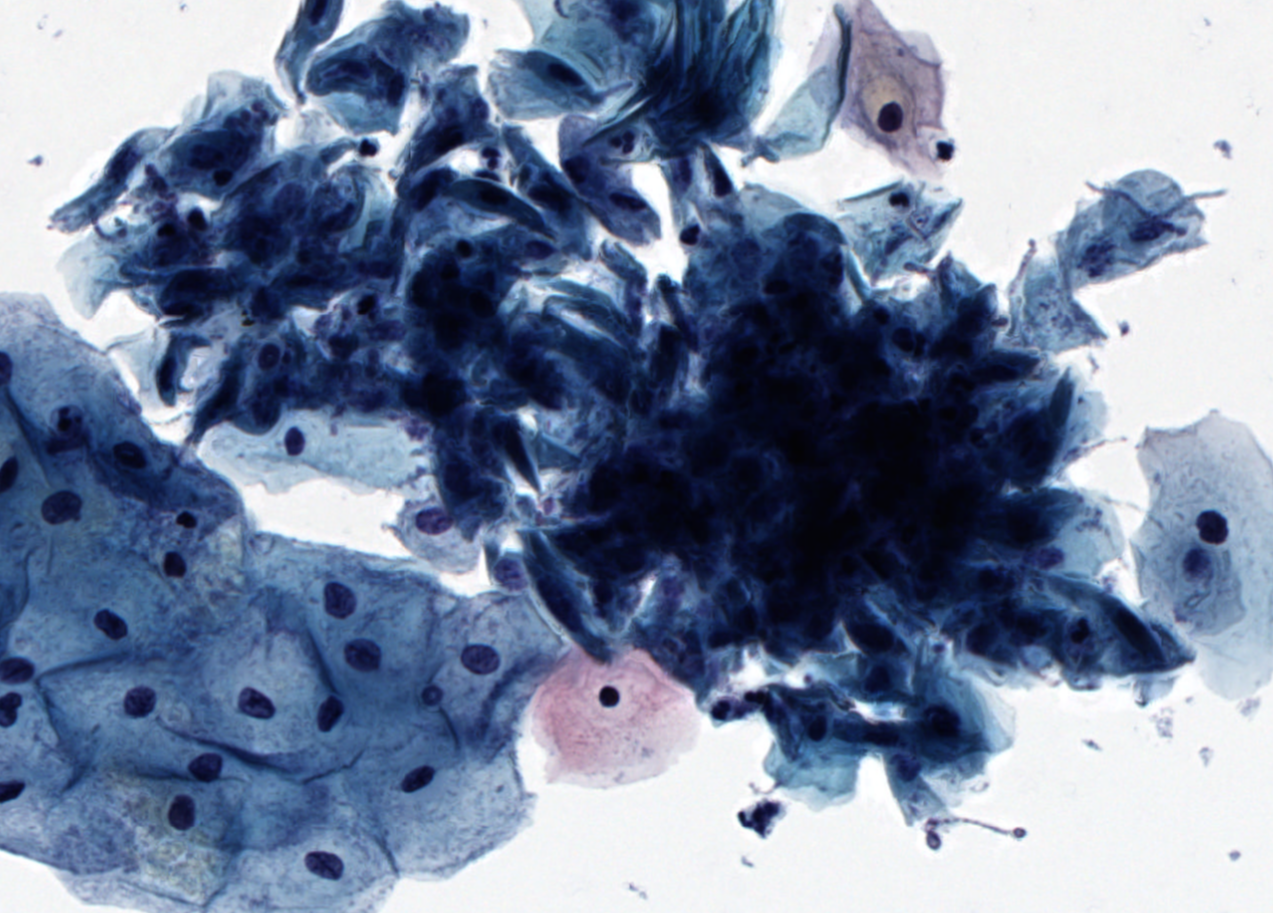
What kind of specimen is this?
Papanicolaou-stained cervical cytology.
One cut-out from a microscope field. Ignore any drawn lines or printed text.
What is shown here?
The finding here is Candida spp.